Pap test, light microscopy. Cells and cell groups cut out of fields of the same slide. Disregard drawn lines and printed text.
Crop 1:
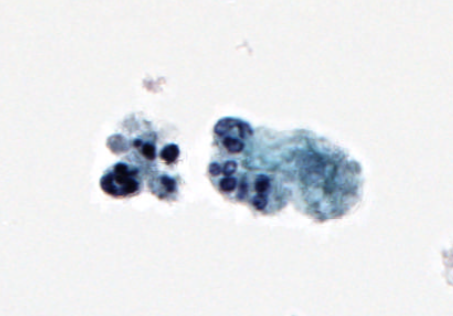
{"finding": "neutrophil(s)"}
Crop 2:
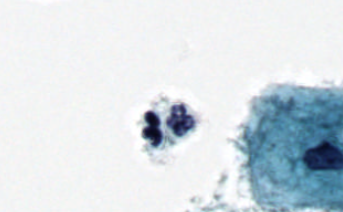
{"finding": "neutrophil(s)"}